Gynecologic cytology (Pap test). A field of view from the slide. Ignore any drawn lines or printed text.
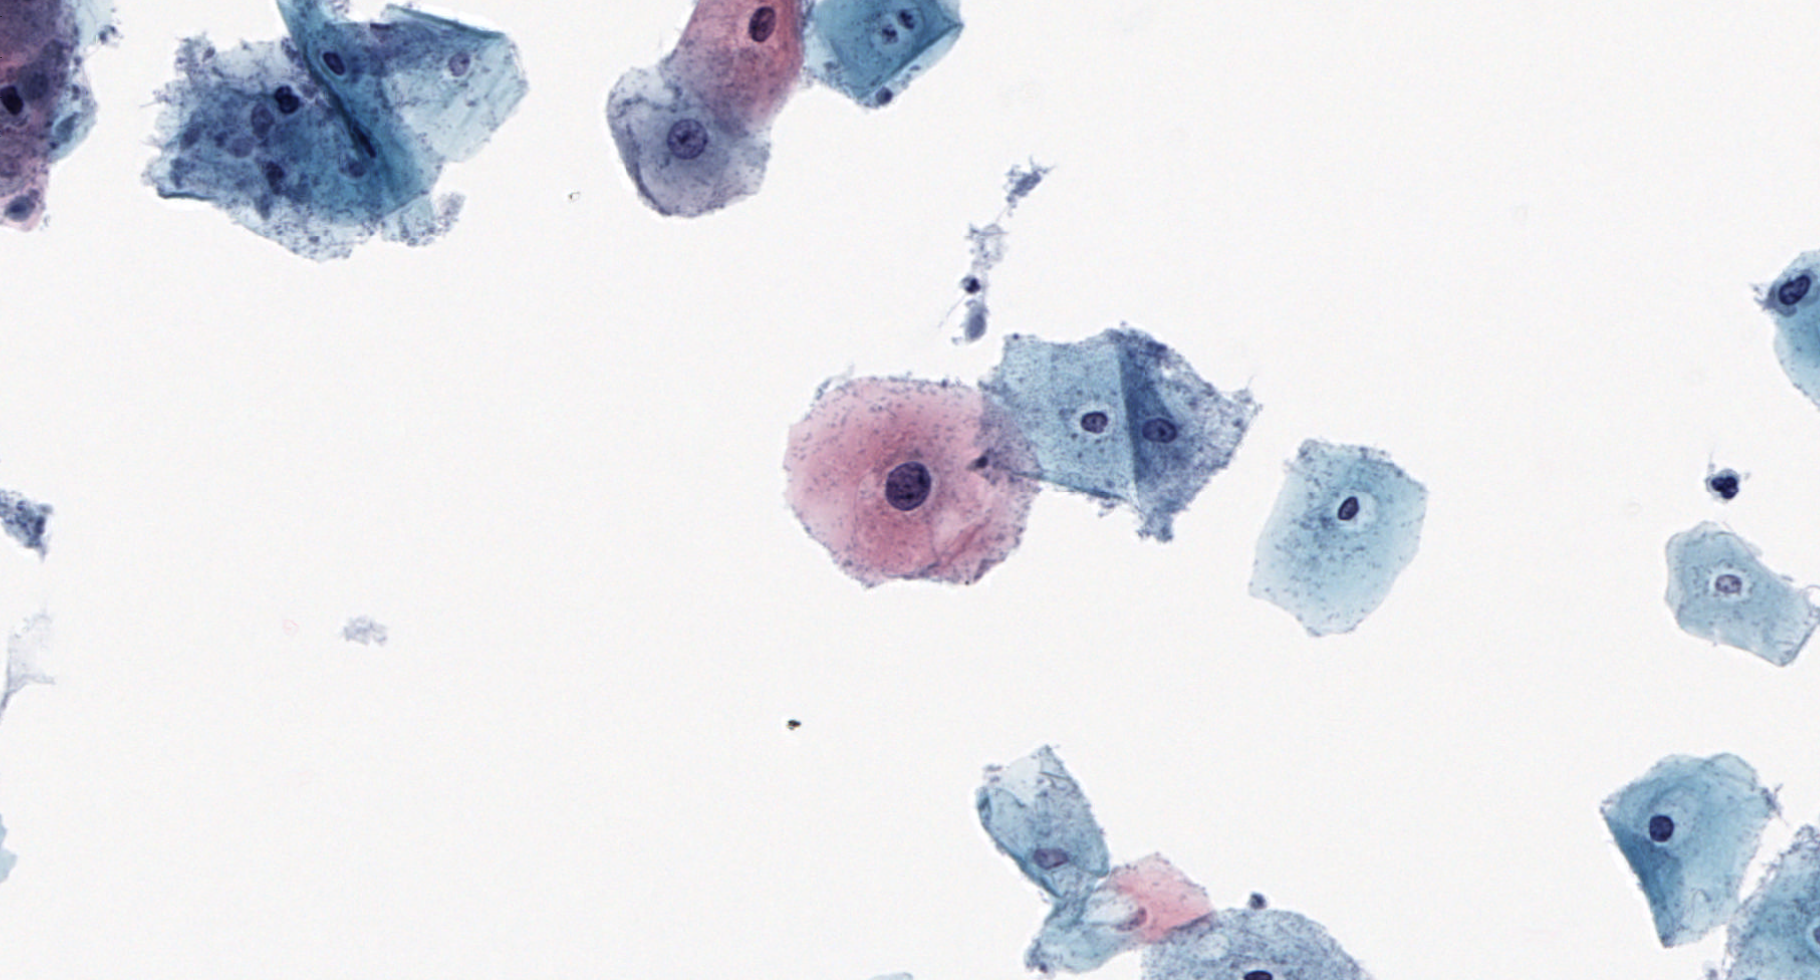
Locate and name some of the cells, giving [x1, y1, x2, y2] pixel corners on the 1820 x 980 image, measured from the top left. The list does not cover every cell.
- [1158, 348, 1539, 712]: squamous cell(s) with a perinuclear halo